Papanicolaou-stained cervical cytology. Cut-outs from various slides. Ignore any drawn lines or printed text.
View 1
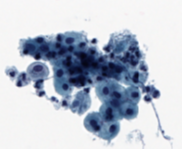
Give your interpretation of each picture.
Read as squamous metaplasia.
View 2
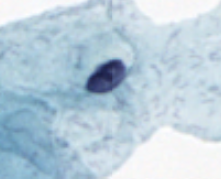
Seen here: intermediate squamous cell(s) (category: normal cellular component).
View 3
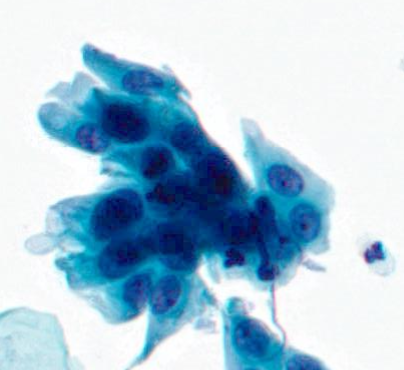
Squamous metaplasia. Category: non-neoplastic finding.